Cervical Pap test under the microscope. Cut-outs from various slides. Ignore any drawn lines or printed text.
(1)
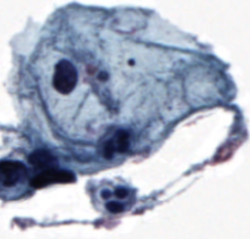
Intermediate squamous cell(s). Category: normal cellular component.
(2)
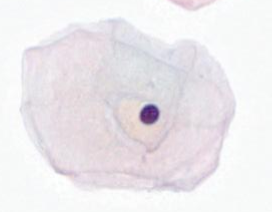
This shows superficial squamous cell(s).
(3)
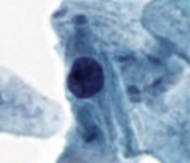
Read as atypical squamous cells of undetermined significance (ASC-US).
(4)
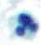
Interpretation: polymorphonuclear neutrophil(s).